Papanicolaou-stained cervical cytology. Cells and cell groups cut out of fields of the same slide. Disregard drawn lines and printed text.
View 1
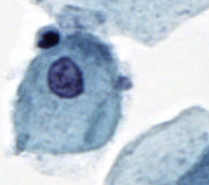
Finding: ASC-US
Category: epithelial cell abnormality, squamous
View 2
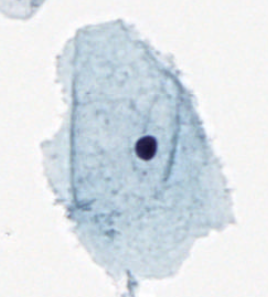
Finding: superficial squamous cell(s)
Category: normal cellular component
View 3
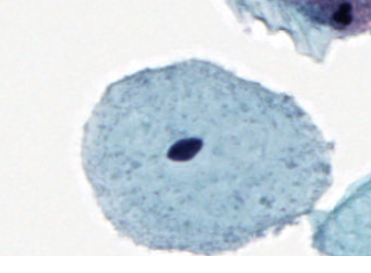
Finding: Gardnerella vaginalis
Category: organism
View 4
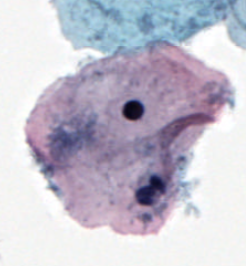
Finding: superficial squamous cell(s)
Category: normal cellular component
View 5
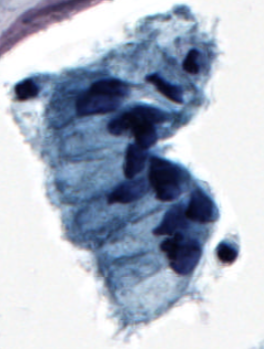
Finding: endocervical glandular cell(s)
Category: normal cellular component
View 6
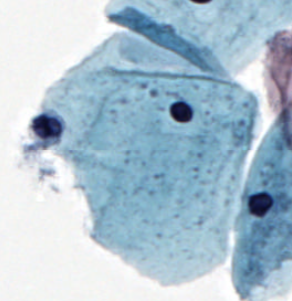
Finding: superficial squamous cell(s)
Category: normal cellular component
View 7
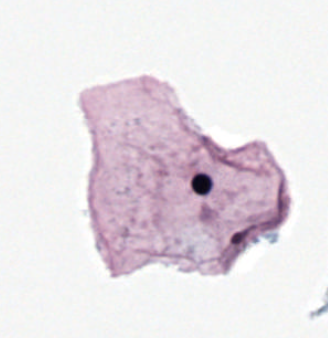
Finding: superficial squamous cell(s)
Category: normal cellular component
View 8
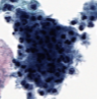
Finding: polymorphonuclear neutrophil(s)